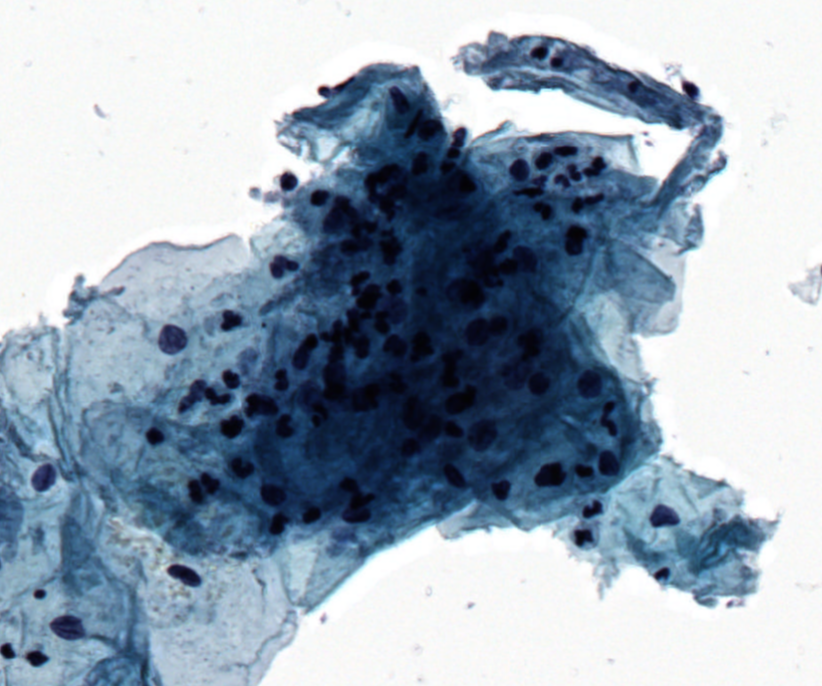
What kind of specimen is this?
Pap test, light microscopy.
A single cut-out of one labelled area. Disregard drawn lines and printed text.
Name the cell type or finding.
Superficial squamous cell(s). Category: normal cellular component.